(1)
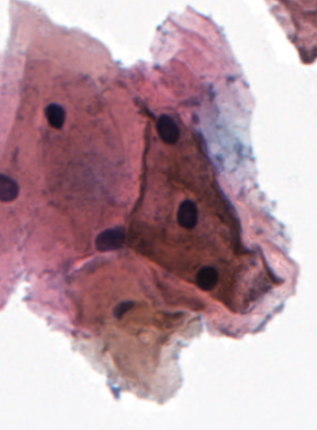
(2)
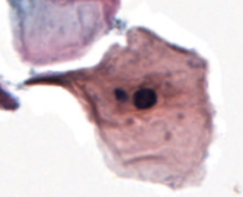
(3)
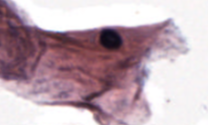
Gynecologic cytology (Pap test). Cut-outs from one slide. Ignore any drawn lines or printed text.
Image 1: superficial squamous cell(s)
Image 2: superficial squamous cell(s)
Image 3: superficial squamous cell(s)